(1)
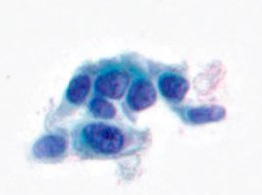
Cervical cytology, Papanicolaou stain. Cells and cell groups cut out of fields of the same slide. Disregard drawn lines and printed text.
{"finding": "HSIL", "category": "epithelial cell abnormality, squamous"}
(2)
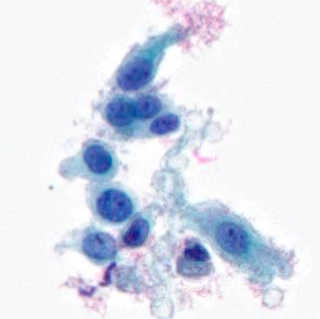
{"finding": "HSIL", "category": "epithelial cell abnormality, squamous"}
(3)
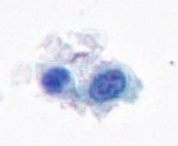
{"finding": "HSIL", "category": "epithelial cell abnormality, squamous"}
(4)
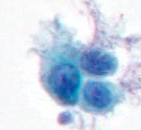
{"finding": "HSIL", "category": "epithelial cell abnormality, squamous"}